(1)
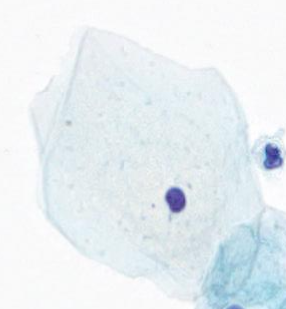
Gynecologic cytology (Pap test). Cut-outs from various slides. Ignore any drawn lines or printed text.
Read as superficial squamous cell(s).
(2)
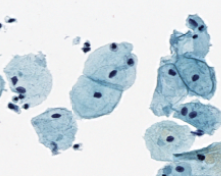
Read as intermediate squamous cell(s).
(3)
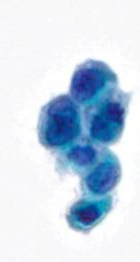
Seen here: HSIL (category: epithelial cell abnormality, squamous).
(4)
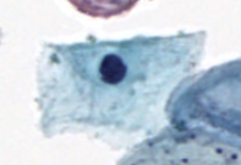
Intermediate squamous cell(s).